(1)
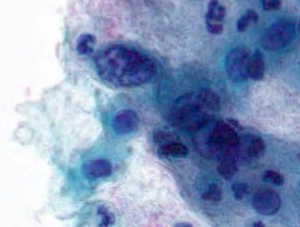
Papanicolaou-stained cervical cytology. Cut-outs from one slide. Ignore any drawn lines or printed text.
Seen here: squamous cell carcinoma (SCC) (category: epithelial cell abnormality, squamous).
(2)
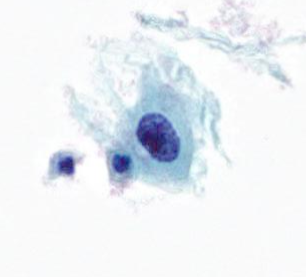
Read as high-grade squamous intraepithelial lesion (HSIL).